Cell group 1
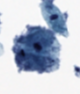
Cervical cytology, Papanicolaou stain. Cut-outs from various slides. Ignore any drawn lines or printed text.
Shift in flora suggestive of bacterial vaginosis.
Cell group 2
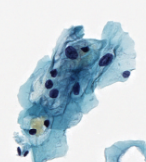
Read as low-grade squamous intraepithelial lesion (LSIL).
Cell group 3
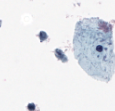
Trichomonas vaginalis. Category: organism.
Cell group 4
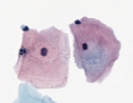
This shows superficial squamous cell(s).